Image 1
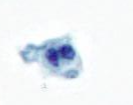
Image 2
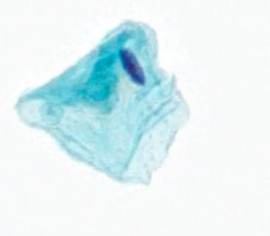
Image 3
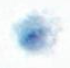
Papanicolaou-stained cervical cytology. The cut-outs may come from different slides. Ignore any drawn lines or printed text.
{"image_1": "neutrophil(s)", "image_2": "intermediate squamous cell(s)", "image_3": "Trichomonas vaginalis"}